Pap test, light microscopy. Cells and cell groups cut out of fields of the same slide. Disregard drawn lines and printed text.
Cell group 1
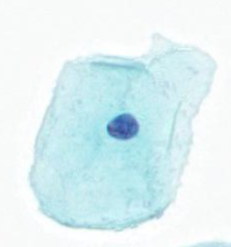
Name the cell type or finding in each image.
Intermediate squamous cell(s).
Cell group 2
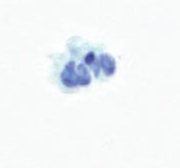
The finding here is polymorphonuclear neutrophil(s).
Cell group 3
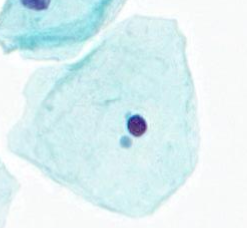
Interpretation: superficial squamous cell(s).
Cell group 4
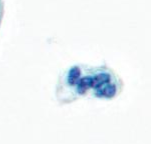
Polymorphonuclear neutrophil(s).
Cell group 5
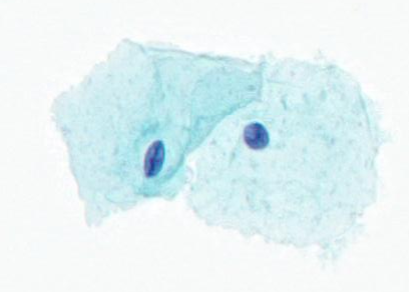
Intermediate squamous cell(s). Category: normal cellular component.
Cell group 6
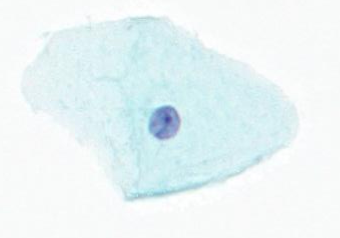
This shows intermediate squamous cell(s).